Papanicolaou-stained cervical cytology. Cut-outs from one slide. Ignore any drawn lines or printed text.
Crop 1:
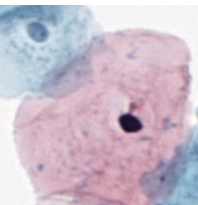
Finding: superficial squamous cell(s)
Category: normal cellular component
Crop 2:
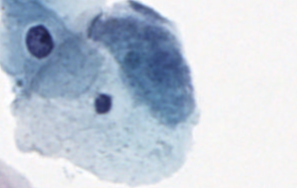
Finding: superficial squamous cell(s)
Category: normal cellular component
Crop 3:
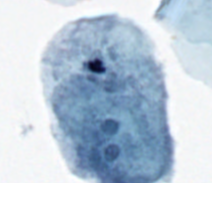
Finding: superficial squamous cell(s)
Category: normal cellular component